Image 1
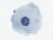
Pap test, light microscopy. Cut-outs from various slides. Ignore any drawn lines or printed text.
Squamous metaplasia.
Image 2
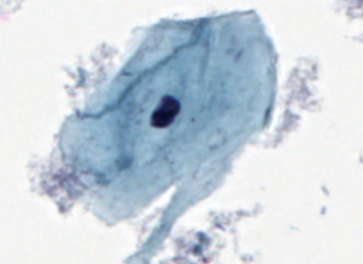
Interpretation: superficial squamous cell(s).
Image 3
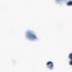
Interpretation: Trichomonas vaginalis.
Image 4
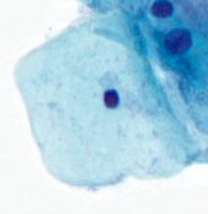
This shows superficial squamous cell(s).
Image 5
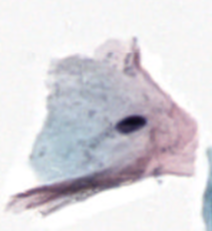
Interpretation: superficial squamous cell(s).
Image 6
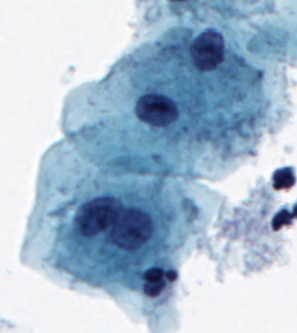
The finding here is intermediate squamous cell(s).
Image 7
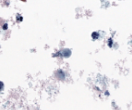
The finding here is Trichomonas vaginalis.
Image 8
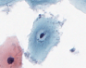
Interpretation: squamous cell(s) with a perinuclear halo.